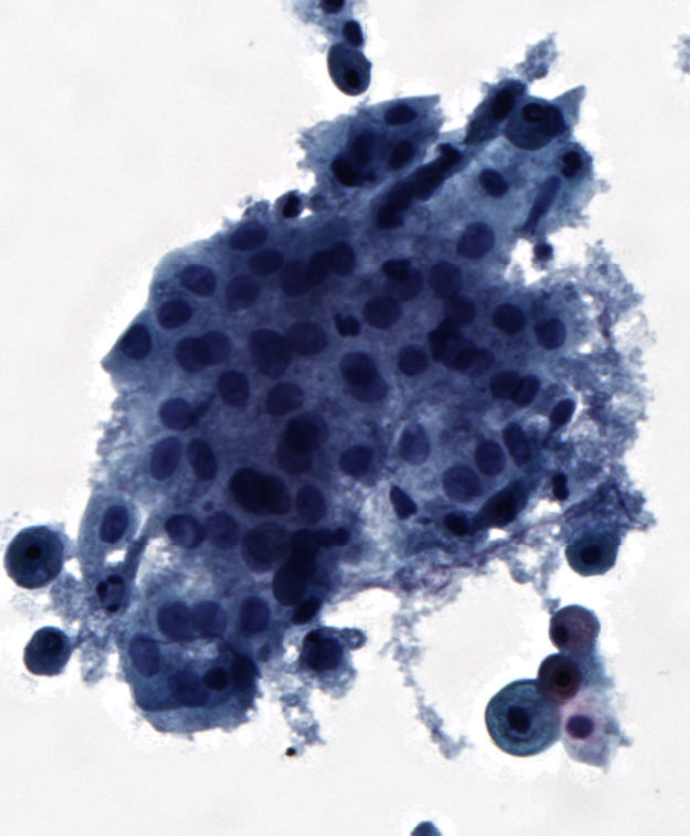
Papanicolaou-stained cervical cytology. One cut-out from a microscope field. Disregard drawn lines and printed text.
{"finding": "parabasal cell(s)", "category": "normal cellular component"}